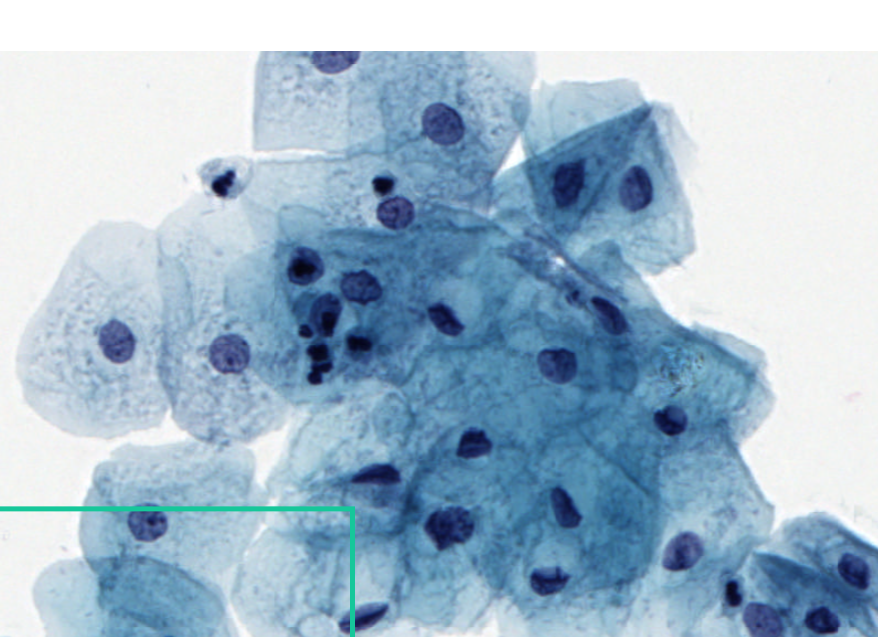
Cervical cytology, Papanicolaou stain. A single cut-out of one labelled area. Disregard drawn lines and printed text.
{"finding": "intermediate squamous cell(s)", "category": "normal cellular component"}